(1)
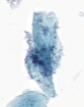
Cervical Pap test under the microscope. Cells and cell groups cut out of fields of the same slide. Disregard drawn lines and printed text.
Finding: shift in flora suggestive of bacterial vaginosis
Category: organism
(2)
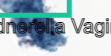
Finding: shift in flora suggestive of bacterial vaginosis
Category: organism
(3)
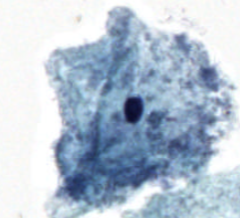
Finding: shift in flora suggestive of bacterial vaginosis
Category: organism
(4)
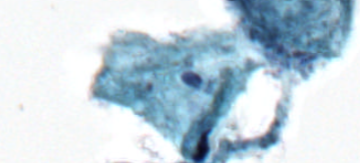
Finding: superficial squamous cell(s)
Category: normal cellular component
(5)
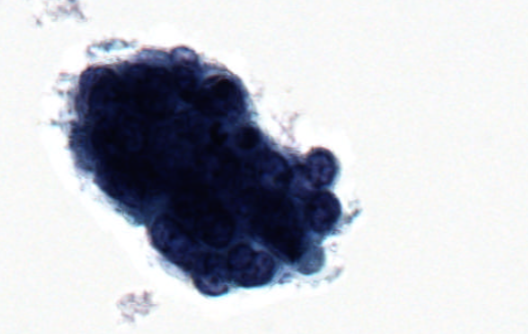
Finding: endometrial cells